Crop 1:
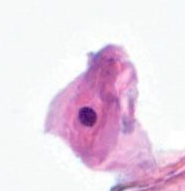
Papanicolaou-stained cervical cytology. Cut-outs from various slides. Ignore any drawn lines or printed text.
Interpretation: superficial squamous cell(s).
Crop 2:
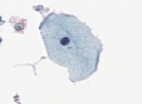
Read as intermediate squamous cell(s).
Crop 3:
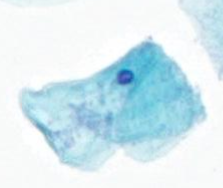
Intermediate squamous cell(s).